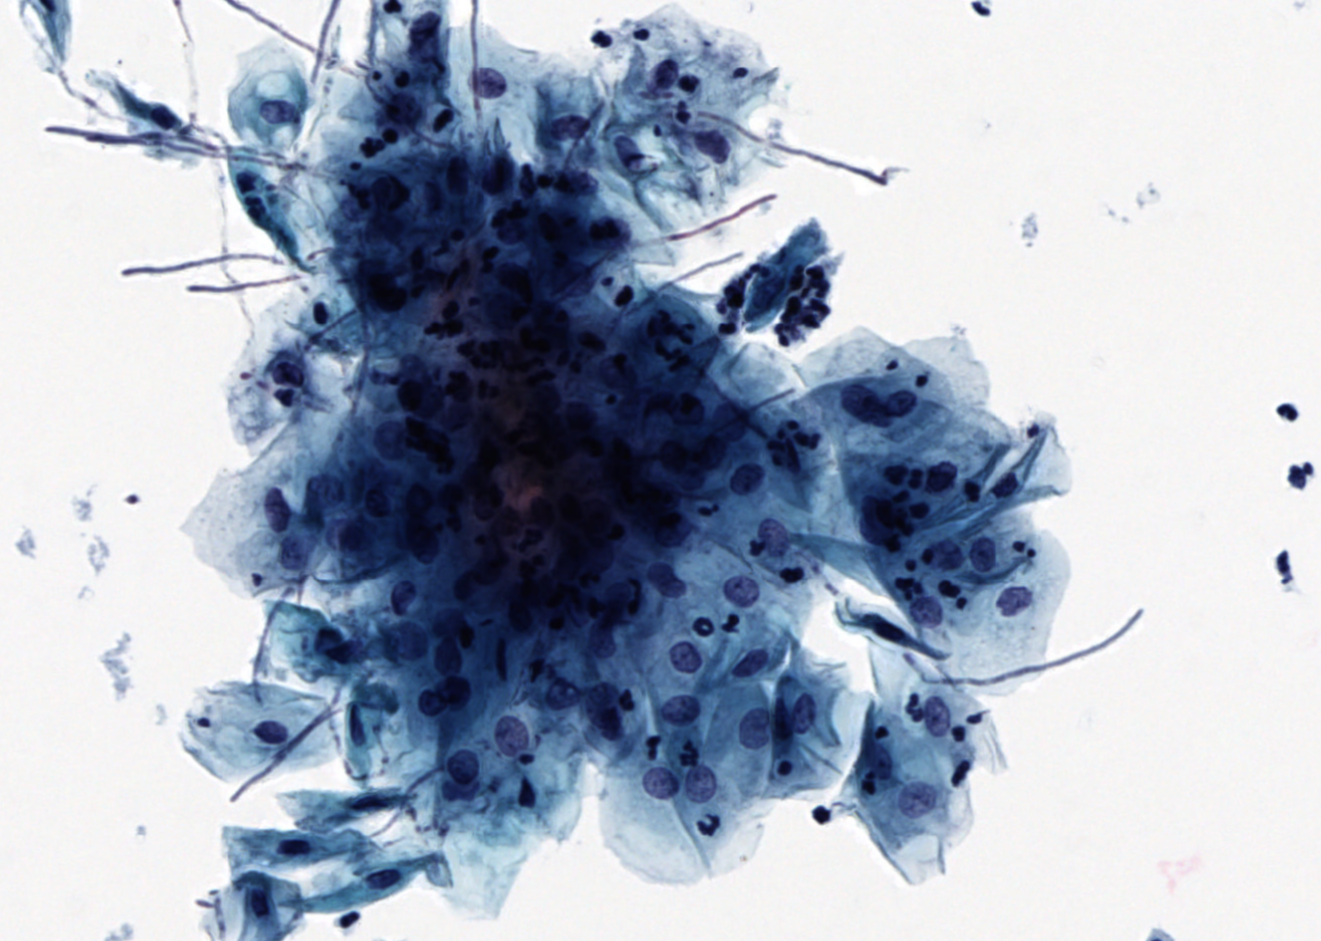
Cervical cytology, Papanicolaou stain.
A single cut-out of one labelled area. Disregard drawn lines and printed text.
Candida spp. Category: organism.